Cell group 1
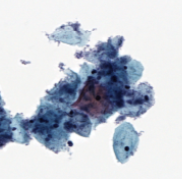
Papanicolaou-stained cervical cytology.
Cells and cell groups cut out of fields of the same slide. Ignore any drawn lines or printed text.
{"finding": "Gardnerella vaginalis", "category": "organism"}
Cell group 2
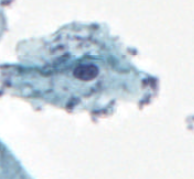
{"finding": "Gardnerella vaginalis", "category": "organism"}
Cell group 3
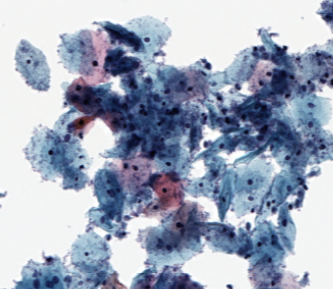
{"finding": "Gardnerella vaginalis", "category": "organism"}
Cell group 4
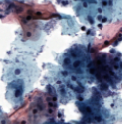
{"finding": "Gardnerella vaginalis", "category": "organism"}
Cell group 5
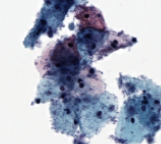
{"finding": "Gardnerella vaginalis", "category": "organism"}
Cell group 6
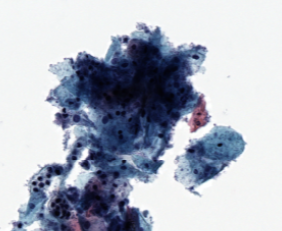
{"finding": "Gardnerella vaginalis", "category": "organism"}
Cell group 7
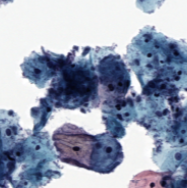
{"finding": "Gardnerella vaginalis", "category": "organism"}
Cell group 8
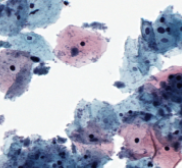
{"finding": "Gardnerella vaginalis", "category": "organism"}